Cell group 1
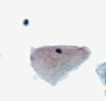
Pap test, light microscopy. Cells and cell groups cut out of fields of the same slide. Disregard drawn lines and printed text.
Finding: superficial squamous cell(s)
Category: normal cellular component
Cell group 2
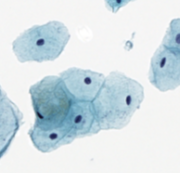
Finding: superficial squamous cell(s)
Category: normal cellular component
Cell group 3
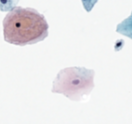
Finding: superficial squamous cell(s)
Category: normal cellular component
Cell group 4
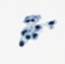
Finding: neutrophil(s)
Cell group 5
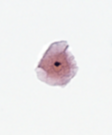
Finding: superficial squamous cell(s)
Category: normal cellular component
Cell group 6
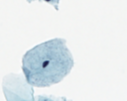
Finding: superficial squamous cell(s)
Category: normal cellular component